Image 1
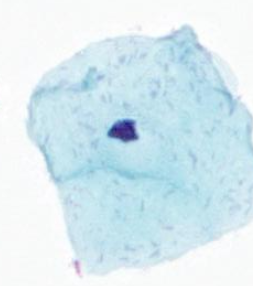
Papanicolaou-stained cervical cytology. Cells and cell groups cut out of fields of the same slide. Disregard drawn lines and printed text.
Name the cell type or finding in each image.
Interpretation: superficial squamous cell(s).
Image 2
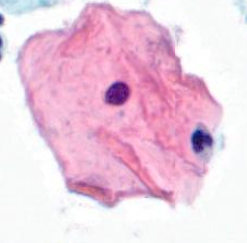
Superficial squamous cell(s). Category: normal cellular component.
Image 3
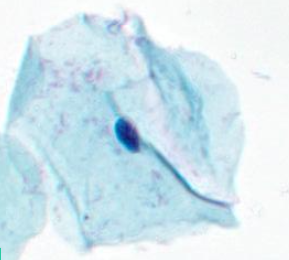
This shows superficial squamous cell(s).
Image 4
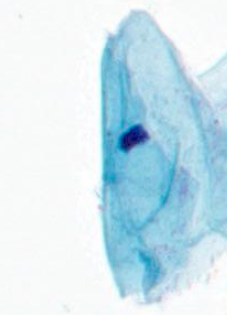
Interpretation: superficial squamous cell(s).